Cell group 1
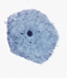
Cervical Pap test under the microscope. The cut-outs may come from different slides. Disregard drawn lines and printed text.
Finding: Gardnerella vaginalis (shift in flora suggestive of bacterial vaginosis)
Category: organism
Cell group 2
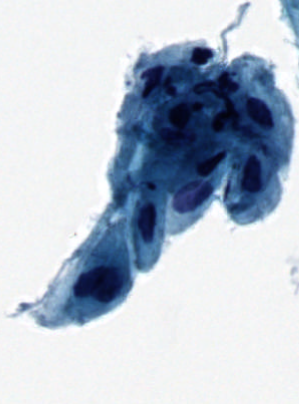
Finding: squamous metaplasia
Category: non-neoplastic finding
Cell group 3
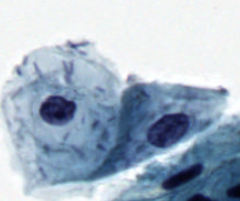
Finding: intermediate squamous cell(s)
Category: normal cellular component
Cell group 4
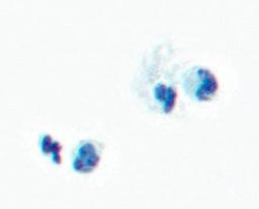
Finding: polymorphonuclear neutrophil(s)
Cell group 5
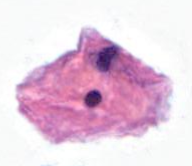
Finding: superficial squamous cell(s)
Category: normal cellular component